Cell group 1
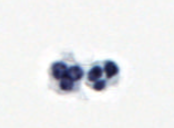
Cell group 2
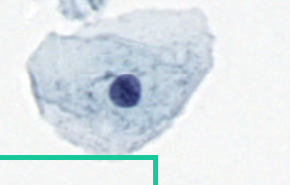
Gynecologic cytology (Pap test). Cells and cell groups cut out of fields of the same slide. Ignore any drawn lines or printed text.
{"cell_group_1": "neutrophil(s)", "cell_group_2": "intermediate squamous cell(s)"}